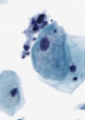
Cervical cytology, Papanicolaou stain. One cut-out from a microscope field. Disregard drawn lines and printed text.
Interpretation: intermediate squamous cell(s).